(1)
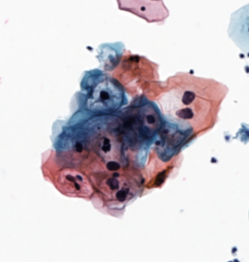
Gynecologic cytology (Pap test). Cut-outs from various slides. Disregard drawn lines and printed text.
{"finding": "LSIL", "category": "epithelial cell abnormality, squamous"}
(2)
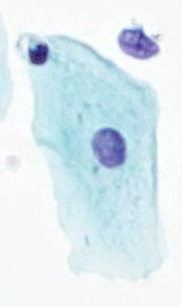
{"finding": "superficial squamous cell(s)", "category": "normal cellular component"}
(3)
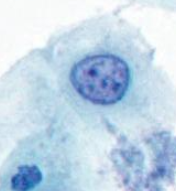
{"finding": "ASC-US", "category": "epithelial cell abnormality, squamous"}
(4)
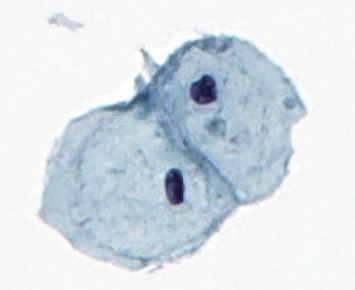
{"finding": "superficial squamous cell(s)", "category": "normal cellular component"}
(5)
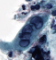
{"finding": "HSV-infected cell(s)", "category": "organism"}
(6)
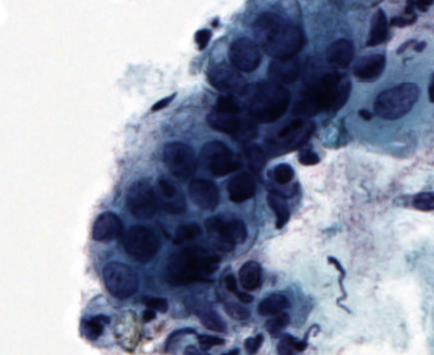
{"finding": "endocervical cell(s)", "category": "normal cellular component"}
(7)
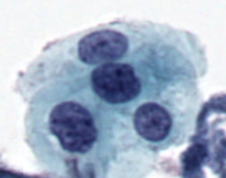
{"finding": "ASC-US", "category": "epithelial cell abnormality, squamous"}
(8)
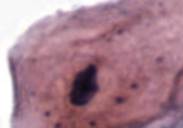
{"finding": "superficial squamous cell(s)", "category": "normal cellular component"}